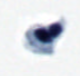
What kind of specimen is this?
Pap test, light microscopy.
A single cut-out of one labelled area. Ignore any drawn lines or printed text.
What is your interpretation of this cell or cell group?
The finding here is polymorphonuclear neutrophil(s).